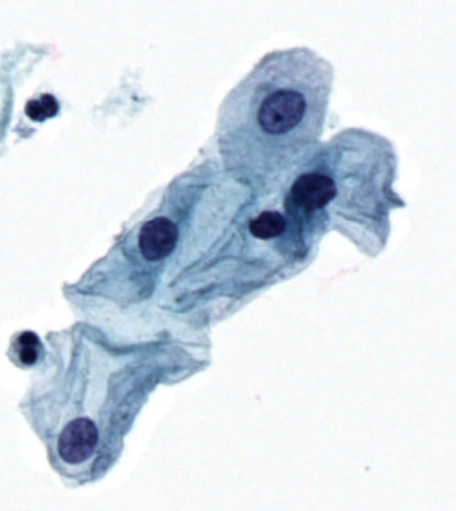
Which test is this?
Cervical Pap test under the microscope.
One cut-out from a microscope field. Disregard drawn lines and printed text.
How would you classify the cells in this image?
Interpretation: intermediate squamous cell(s).